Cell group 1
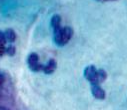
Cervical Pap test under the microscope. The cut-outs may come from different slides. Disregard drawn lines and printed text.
Interpretation: polymorphonuclear neutrophil(s).
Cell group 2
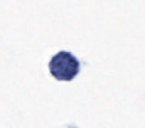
Read as lymphocyte(s).
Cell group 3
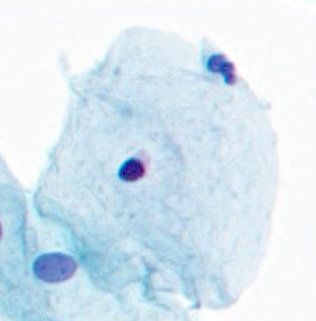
This shows superficial squamous cell(s).